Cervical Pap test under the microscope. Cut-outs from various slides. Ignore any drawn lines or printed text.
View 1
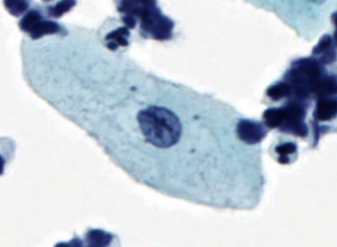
Interpretation: intermediate squamous cell(s).
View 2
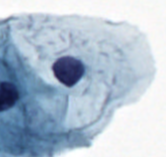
Intermediate squamous cell(s). Category: normal cellular component.
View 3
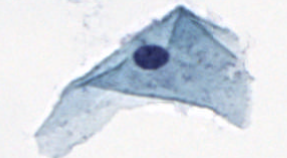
Interpretation: intermediate squamous cell(s).
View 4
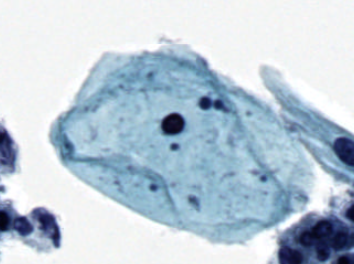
Seen here: superficial squamous cell(s) (category: normal cellular component).
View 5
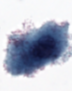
Read as cellular changes consistent with herpes simplex virus.
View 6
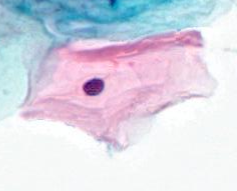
Interpretation: superficial squamous cell(s).
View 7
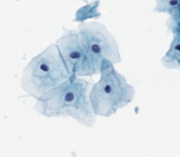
Intermediate squamous cell(s).
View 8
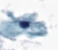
The finding here is intermediate squamous cell(s).